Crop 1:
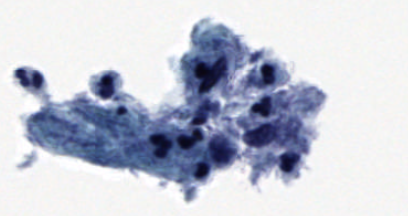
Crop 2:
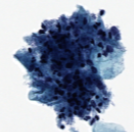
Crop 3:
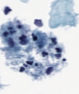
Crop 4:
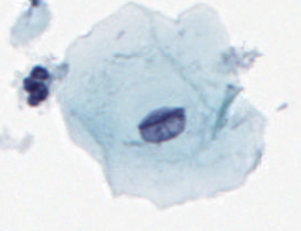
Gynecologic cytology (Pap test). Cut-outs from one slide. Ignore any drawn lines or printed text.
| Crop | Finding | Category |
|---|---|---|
| 1 | neutrophil(s) | - |
| 2 | neutrophil(s) | - |
| 3 | neutrophil(s) | - |
| 4 | intermediate squamous cell(s) | normal cellular component |